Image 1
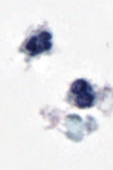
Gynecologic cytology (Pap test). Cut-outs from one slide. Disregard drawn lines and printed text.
Finding: polymorphonuclear neutrophil(s)
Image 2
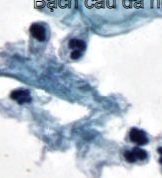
Finding: polymorphonuclear neutrophil(s)
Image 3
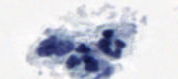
Finding: polymorphonuclear neutrophil(s)
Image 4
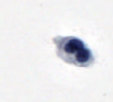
Finding: polymorphonuclear neutrophil(s)
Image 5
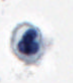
Finding: polymorphonuclear neutrophil(s)
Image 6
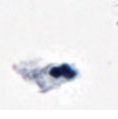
Finding: polymorphonuclear neutrophil(s)
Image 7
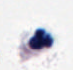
Finding: polymorphonuclear neutrophil(s)
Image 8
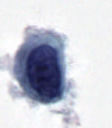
Finding: atypical glandular cells, favor neoplastic (AGC-FN)
Category: epithelial cell abnormality, glandular